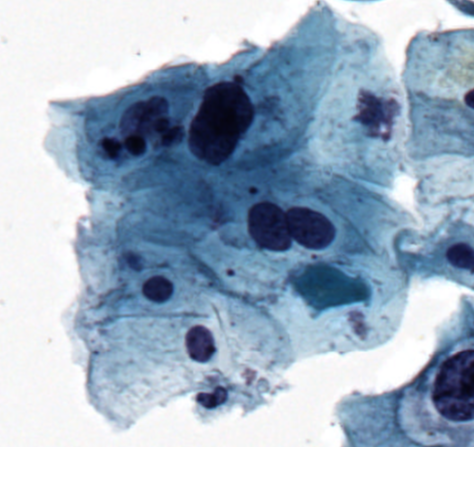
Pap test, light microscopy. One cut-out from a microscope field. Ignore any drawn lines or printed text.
Read as low-grade squamous intraepithelial lesion (LSIL).